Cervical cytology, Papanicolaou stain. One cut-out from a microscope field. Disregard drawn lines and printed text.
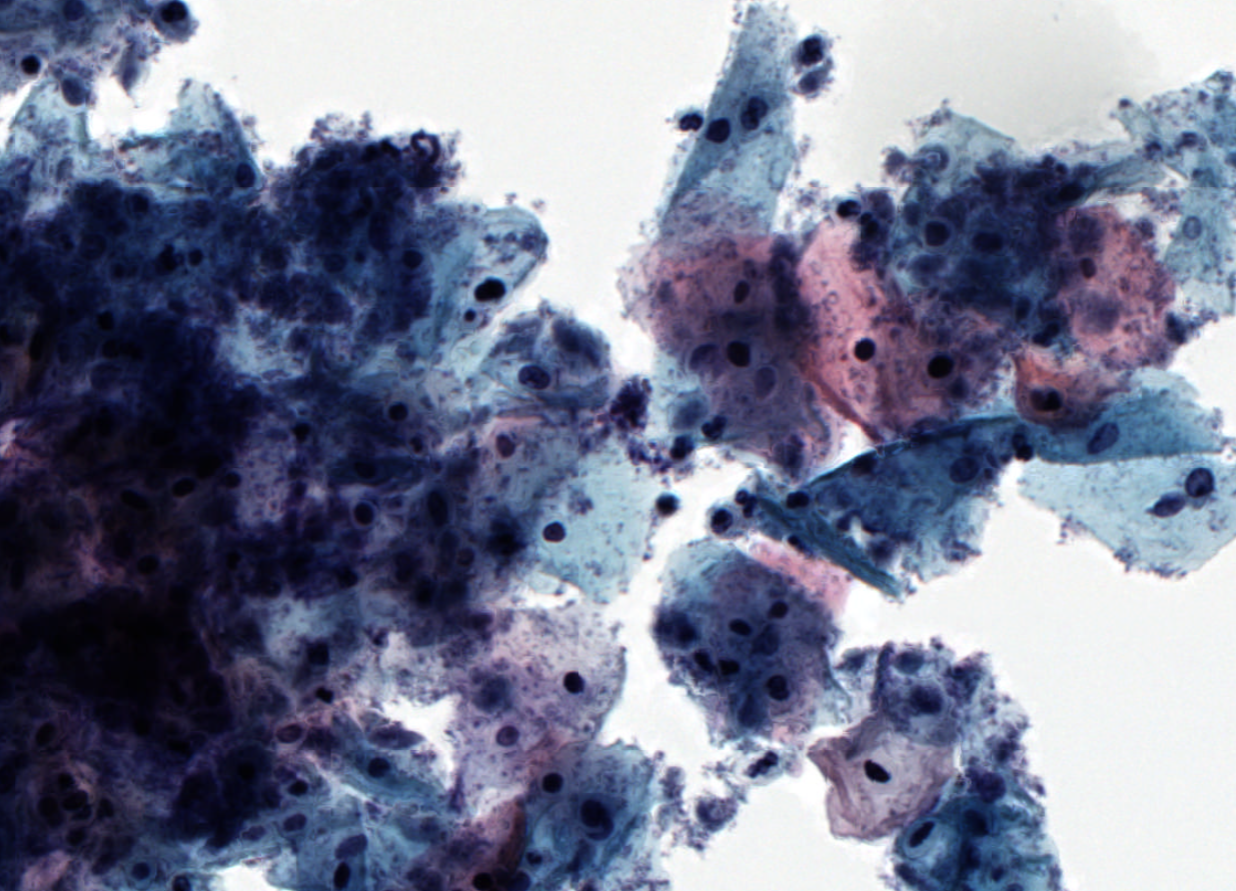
Shift in flora suggestive of bacterial vaginosis. Category: organism.